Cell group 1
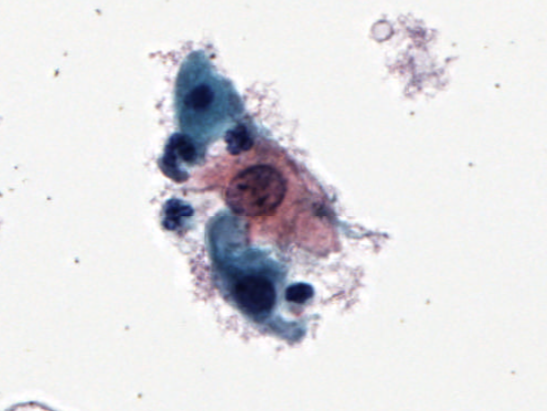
Pap test, light microscopy.
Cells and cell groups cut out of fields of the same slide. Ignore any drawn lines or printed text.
Finding: squamous cell carcinoma (SCC)
Category: epithelial cell abnormality, squamous
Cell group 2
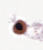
Finding: ASC-H
Category: epithelial cell abnormality, squamous